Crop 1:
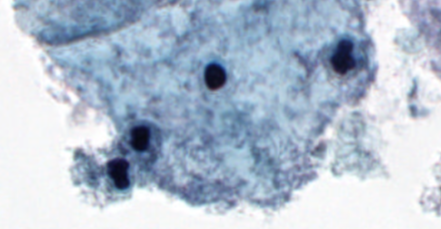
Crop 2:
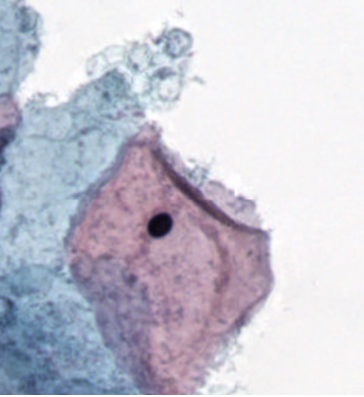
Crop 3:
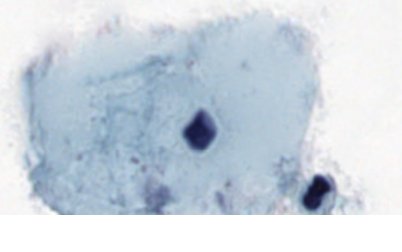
Cervical Pap test under the microscope.
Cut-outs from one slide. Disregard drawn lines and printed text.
Crop 1: superficial squamous cell(s)
Crop 2: superficial squamous cell(s)
Crop 3: superficial squamous cell(s)